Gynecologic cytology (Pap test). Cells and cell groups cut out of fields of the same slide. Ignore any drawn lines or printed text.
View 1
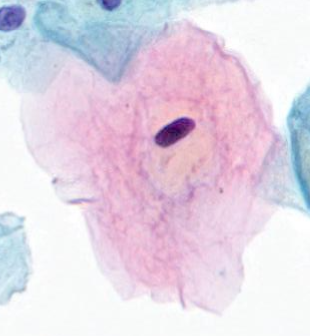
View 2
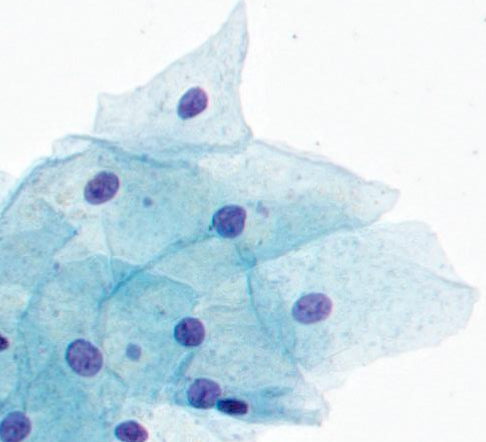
View 1: superficial squamous cell(s)
View 2: intermediate squamous cell(s)